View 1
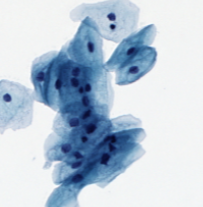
Cervical Pap test under the microscope.
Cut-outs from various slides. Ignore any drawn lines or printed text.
The finding here is intermediate squamous cell(s).
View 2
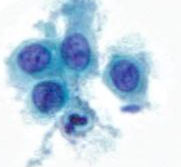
Squamous metaplasia. Category: non-neoplastic finding.
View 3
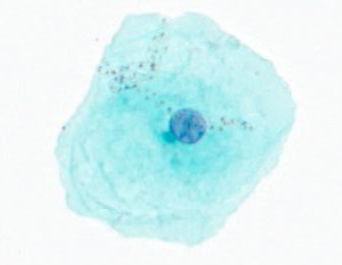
This shows intermediate squamous cell(s).
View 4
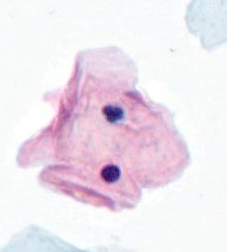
Superficial squamous cell(s). Category: normal cellular component.
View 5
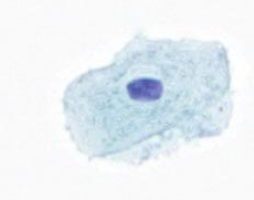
Intermediate squamous cell(s). Category: normal cellular component.
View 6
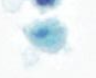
Interpretation: Trichomonas vaginalis.